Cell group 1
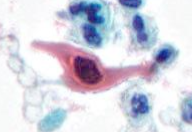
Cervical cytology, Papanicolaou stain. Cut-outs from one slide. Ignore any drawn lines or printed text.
The finding here is high-grade squamous intraepithelial lesion (HSIL).
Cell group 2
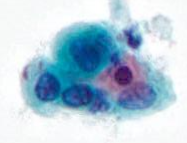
Interpretation: high-grade squamous intraepithelial lesion (HSIL).
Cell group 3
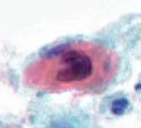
Read as squamous cell carcinoma.